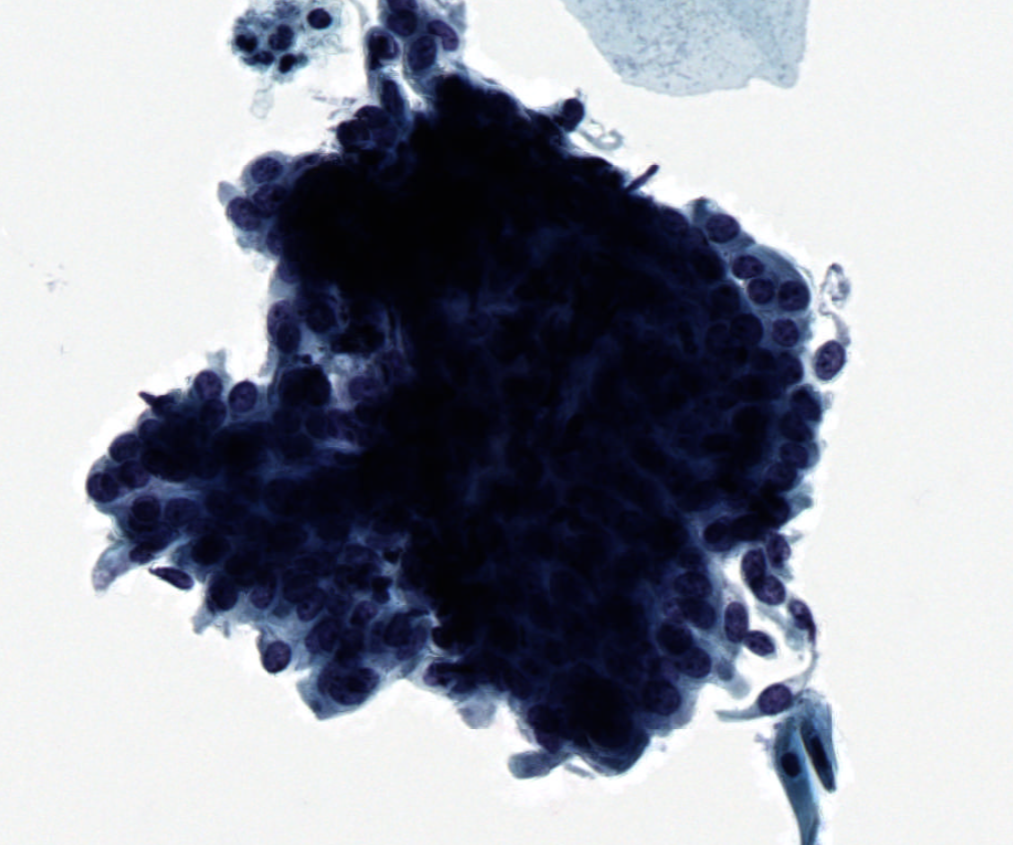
Papanicolaou-stained cervical cytology.
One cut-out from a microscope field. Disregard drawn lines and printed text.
Finding: endocervical glandular cell(s)
Category: normal cellular component